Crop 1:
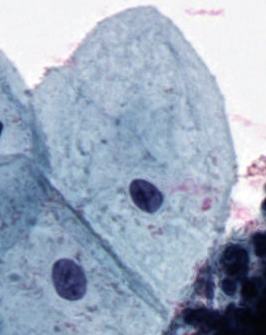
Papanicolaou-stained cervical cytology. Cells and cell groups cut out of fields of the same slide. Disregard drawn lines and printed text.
Interpretation: intermediate squamous cell(s).
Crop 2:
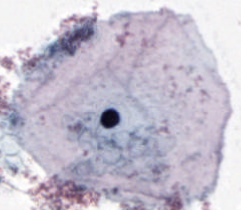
Seen here: superficial squamous cell(s) (category: normal cellular component).
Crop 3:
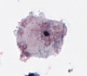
The finding here is superficial squamous cell(s).
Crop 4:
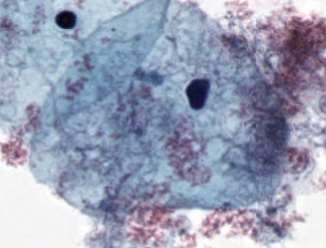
Seen here: intermediate squamous cell(s) (category: normal cellular component).
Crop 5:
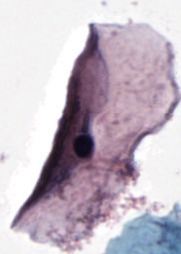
Superficial squamous cell(s). Category: normal cellular component.
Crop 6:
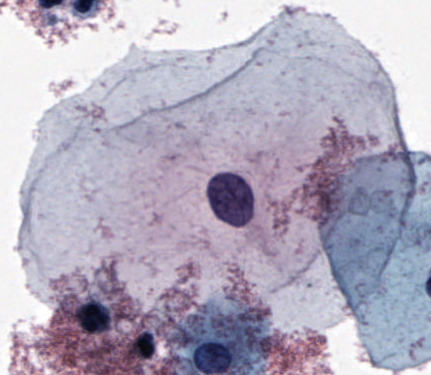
Superficial squamous cell(s). Category: normal cellular component.